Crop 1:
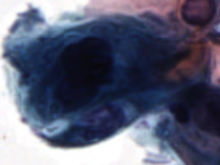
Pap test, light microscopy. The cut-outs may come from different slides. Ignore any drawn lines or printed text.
The finding here is ASC-US.
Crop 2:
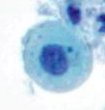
Parabasal cell(s).
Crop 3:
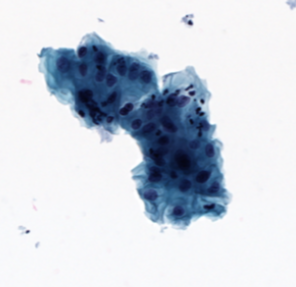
Low-grade squamous intraepithelial lesion (LSIL). Category: epithelial cell abnormality, squamous.